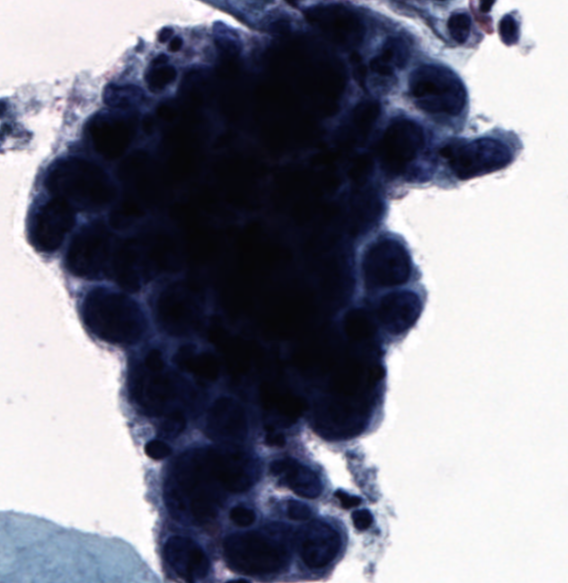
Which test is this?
Cervical Pap test under the microscope.
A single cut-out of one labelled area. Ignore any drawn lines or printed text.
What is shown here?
Seen here: high-grade squamous intraepithelial lesion (HSIL) (category: epithelial cell abnormality, squamous).